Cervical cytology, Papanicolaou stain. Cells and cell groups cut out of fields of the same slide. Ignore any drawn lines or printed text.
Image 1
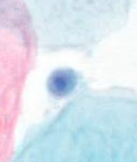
Seen here: Trichomonas vaginalis (category: organism).
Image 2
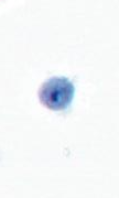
Seen here: Trichomonas vaginalis (category: organism).
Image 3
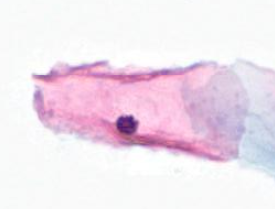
Interpretation: superficial squamous cell(s).
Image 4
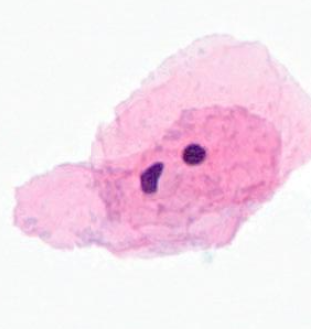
Superficial squamous cell(s). Category: normal cellular component.
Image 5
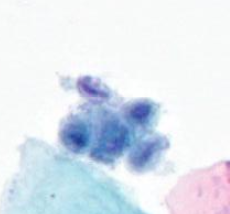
Trichomonas vaginalis.
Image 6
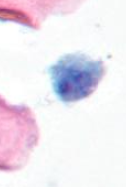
Interpretation: Trichomonas vaginalis.